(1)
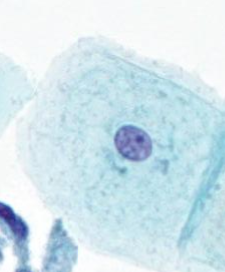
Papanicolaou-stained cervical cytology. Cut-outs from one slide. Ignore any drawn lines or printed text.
Intermediate squamous cell(s).
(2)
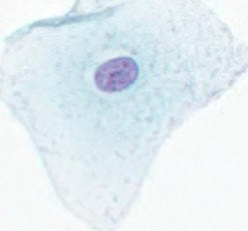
Intermediate squamous cell(s). Category: normal cellular component.
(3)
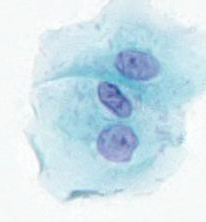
Intermediate squamous cell(s).
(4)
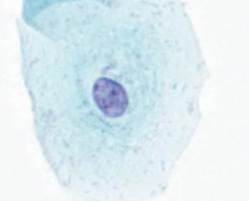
Intermediate squamous cell(s). Category: normal cellular component.
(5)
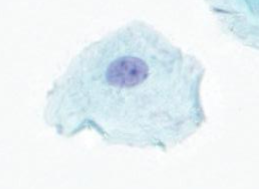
This shows intermediate squamous cell(s).
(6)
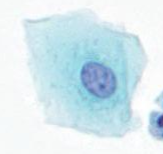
Intermediate squamous cell(s). Category: normal cellular component.
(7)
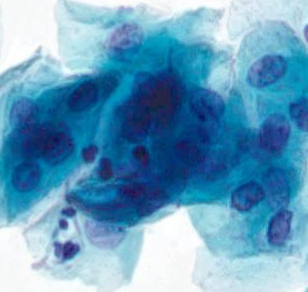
Intermediate squamous cell(s).
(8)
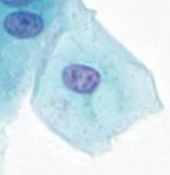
Interpretation: intermediate squamous cell(s).